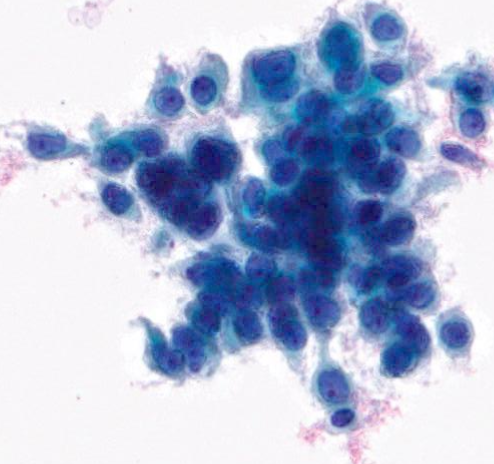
Cervical Pap test under the microscope.
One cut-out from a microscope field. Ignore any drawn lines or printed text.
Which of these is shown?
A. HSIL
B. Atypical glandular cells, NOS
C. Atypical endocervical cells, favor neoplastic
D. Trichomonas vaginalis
A. HSIL